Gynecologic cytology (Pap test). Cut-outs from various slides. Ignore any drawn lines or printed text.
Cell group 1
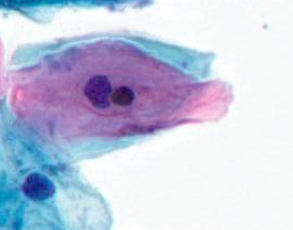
Read as superficial squamous cell(s).
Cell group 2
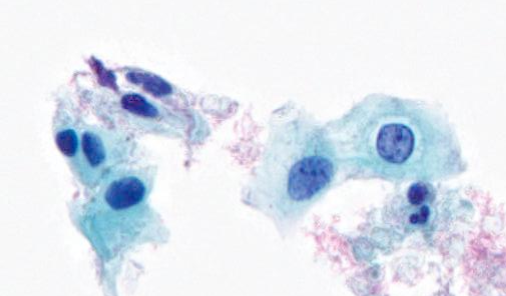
This shows HSIL.
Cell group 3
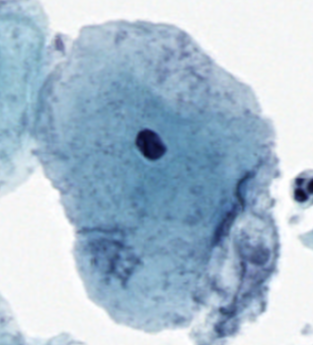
Seen here: intermediate squamous cell(s) (category: normal cellular component).
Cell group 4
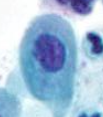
Interpretation: squamous metaplasia.
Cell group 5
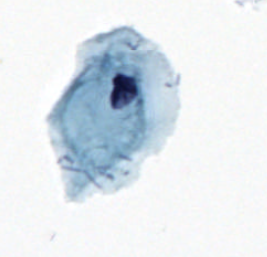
This shows intermediate squamous cell(s).